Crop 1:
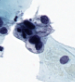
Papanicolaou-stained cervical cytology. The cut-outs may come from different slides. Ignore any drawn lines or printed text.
This shows high-grade squamous intraepithelial lesion (HSIL).
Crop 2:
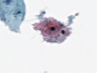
Superficial squamous cell(s).
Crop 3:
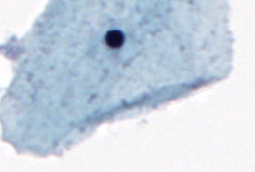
Read as superficial squamous cell(s).
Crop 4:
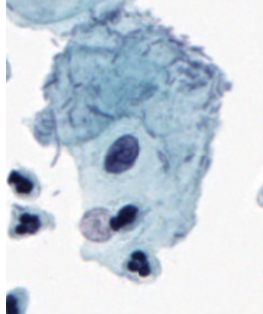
Interpretation: intermediate squamous cell(s).